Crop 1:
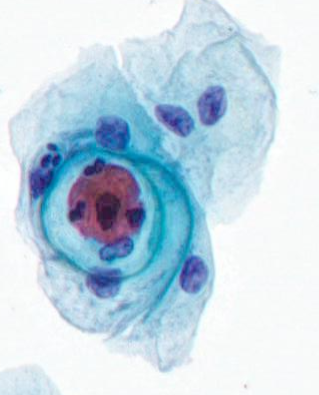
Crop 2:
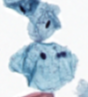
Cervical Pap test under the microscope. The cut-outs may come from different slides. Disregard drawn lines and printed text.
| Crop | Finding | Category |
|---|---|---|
| 1 | keratotic change | non-neoplastic finding |
| 2 | superficial squamous cell(s) | normal cellular component |